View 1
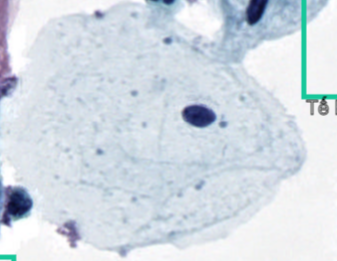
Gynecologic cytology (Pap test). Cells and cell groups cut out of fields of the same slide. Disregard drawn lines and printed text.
Read as superficial squamous cell(s).
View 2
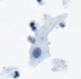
Read as squamous metaplasia.